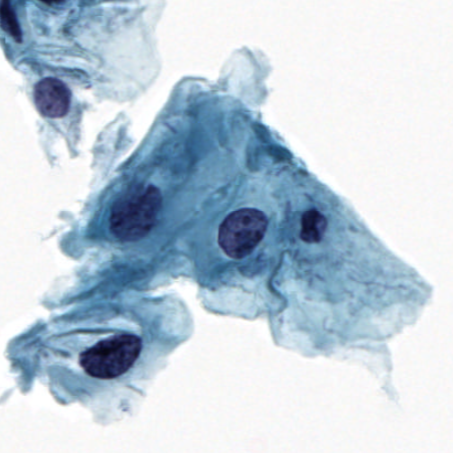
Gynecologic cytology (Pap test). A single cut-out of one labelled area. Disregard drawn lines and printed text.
This shows ASC-US.